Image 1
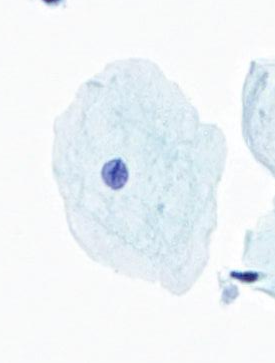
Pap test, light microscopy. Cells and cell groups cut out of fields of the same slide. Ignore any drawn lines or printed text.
Finding: intermediate squamous cell(s)
Category: normal cellular component
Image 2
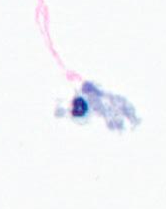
Finding: neutrophil(s)
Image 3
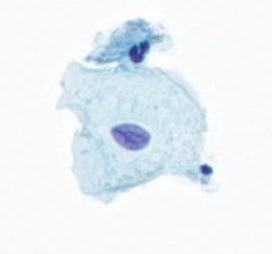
Finding: intermediate squamous cell(s)
Category: normal cellular component
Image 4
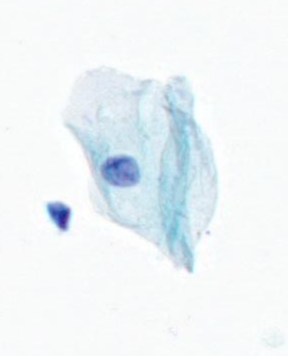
Finding: intermediate squamous cell(s)
Category: normal cellular component
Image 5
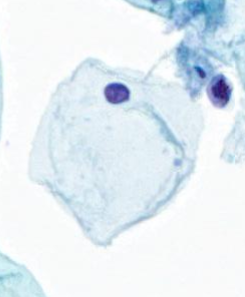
Finding: superficial squamous cell(s)
Category: normal cellular component